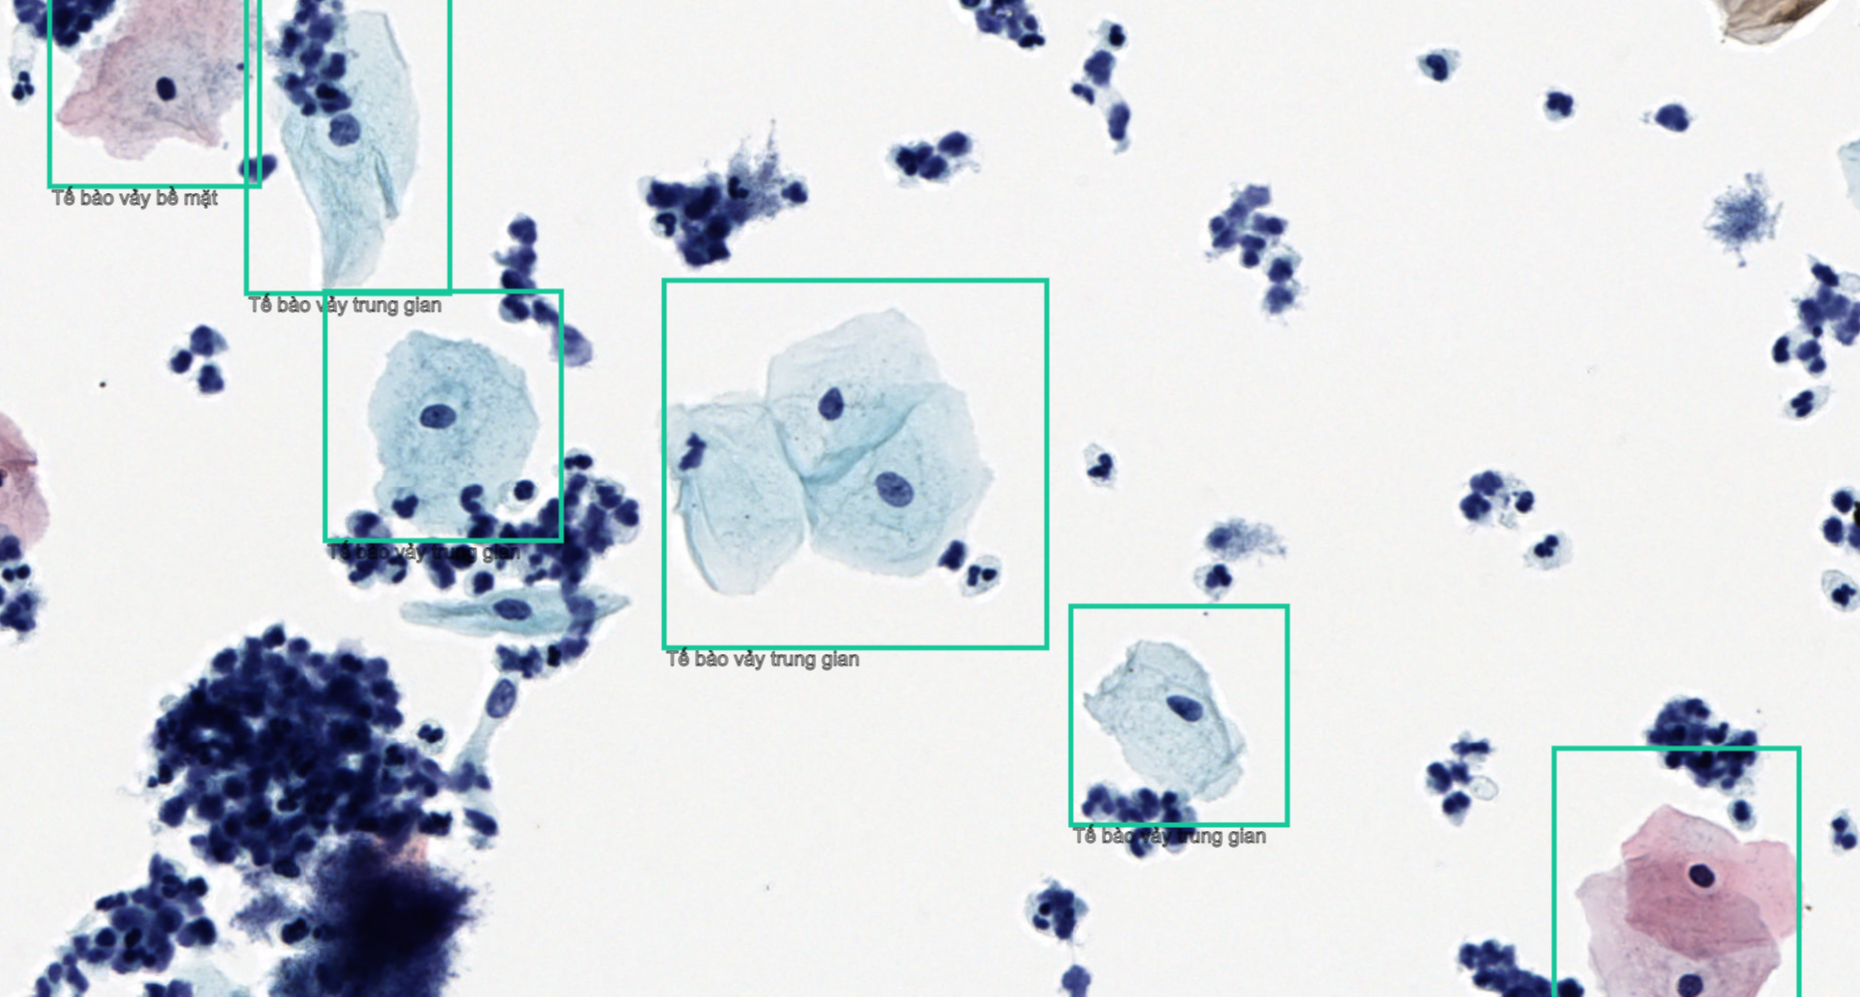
Gynecologic cytology (Pap test).
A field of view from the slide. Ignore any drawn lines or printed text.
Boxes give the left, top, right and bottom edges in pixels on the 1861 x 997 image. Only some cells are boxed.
- left=50, top=0, right=260, bottom=187: superficial squamous cell(s)
- left=326, top=292, right=562, bottom=541: intermediate squamous cell(s)
- left=665, top=281, right=1047, bottom=648: intermediate squamous cell(s)
- left=1071, top=607, right=1288, bottom=825: intermediate squamous cell(s)
- left=1437, top=419, right=1594, bottom=642: neutrophil(s)
- left=1555, top=749, right=1800, bottom=997: superficial squamous cell(s)
- left=1778, top=233, right=1861, bottom=476: neutrophil(s)